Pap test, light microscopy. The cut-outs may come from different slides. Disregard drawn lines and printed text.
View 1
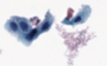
{"finding": "squamous metaplasia", "category": "non-neoplastic finding"}
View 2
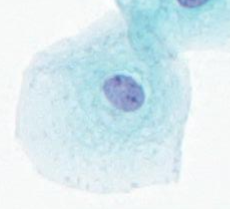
{"finding": "intermediate squamous cell(s)", "category": "normal cellular component"}
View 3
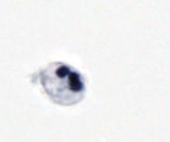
{"finding": "neutrophil(s)"}
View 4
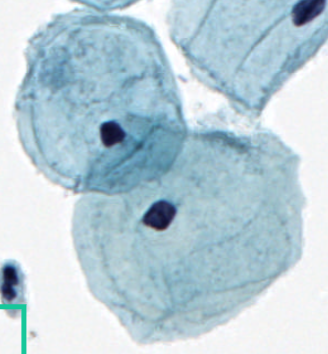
{"finding": "intermediate squamous cell(s)", "category": "normal cellular component"}
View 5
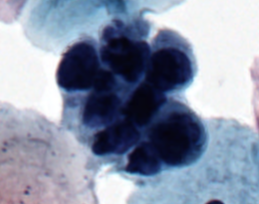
{"finding": "adenocarcinoma in situ", "category": "epithelial cell abnormality, glandular"}